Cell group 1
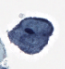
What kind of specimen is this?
Cervical Pap test under the microscope.
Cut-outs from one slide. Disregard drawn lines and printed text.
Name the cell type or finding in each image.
Gardnerella vaginalis.
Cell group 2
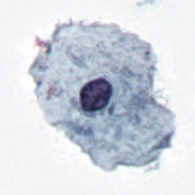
Intermediate squamous cell(s).
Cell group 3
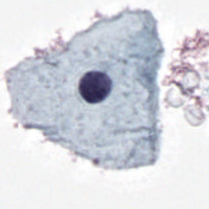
Intermediate squamous cell(s). Category: normal cellular component.
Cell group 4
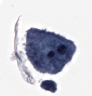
Seen here: Gardnerella vaginalis (category: organism).
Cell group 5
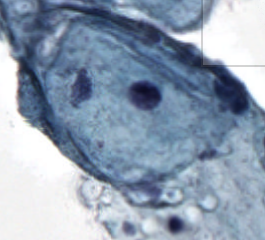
The finding here is superficial squamous cell(s).
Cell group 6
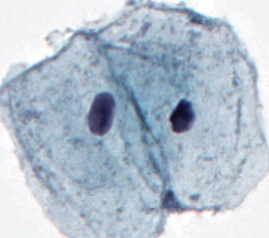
Interpretation: superficial squamous cell(s).